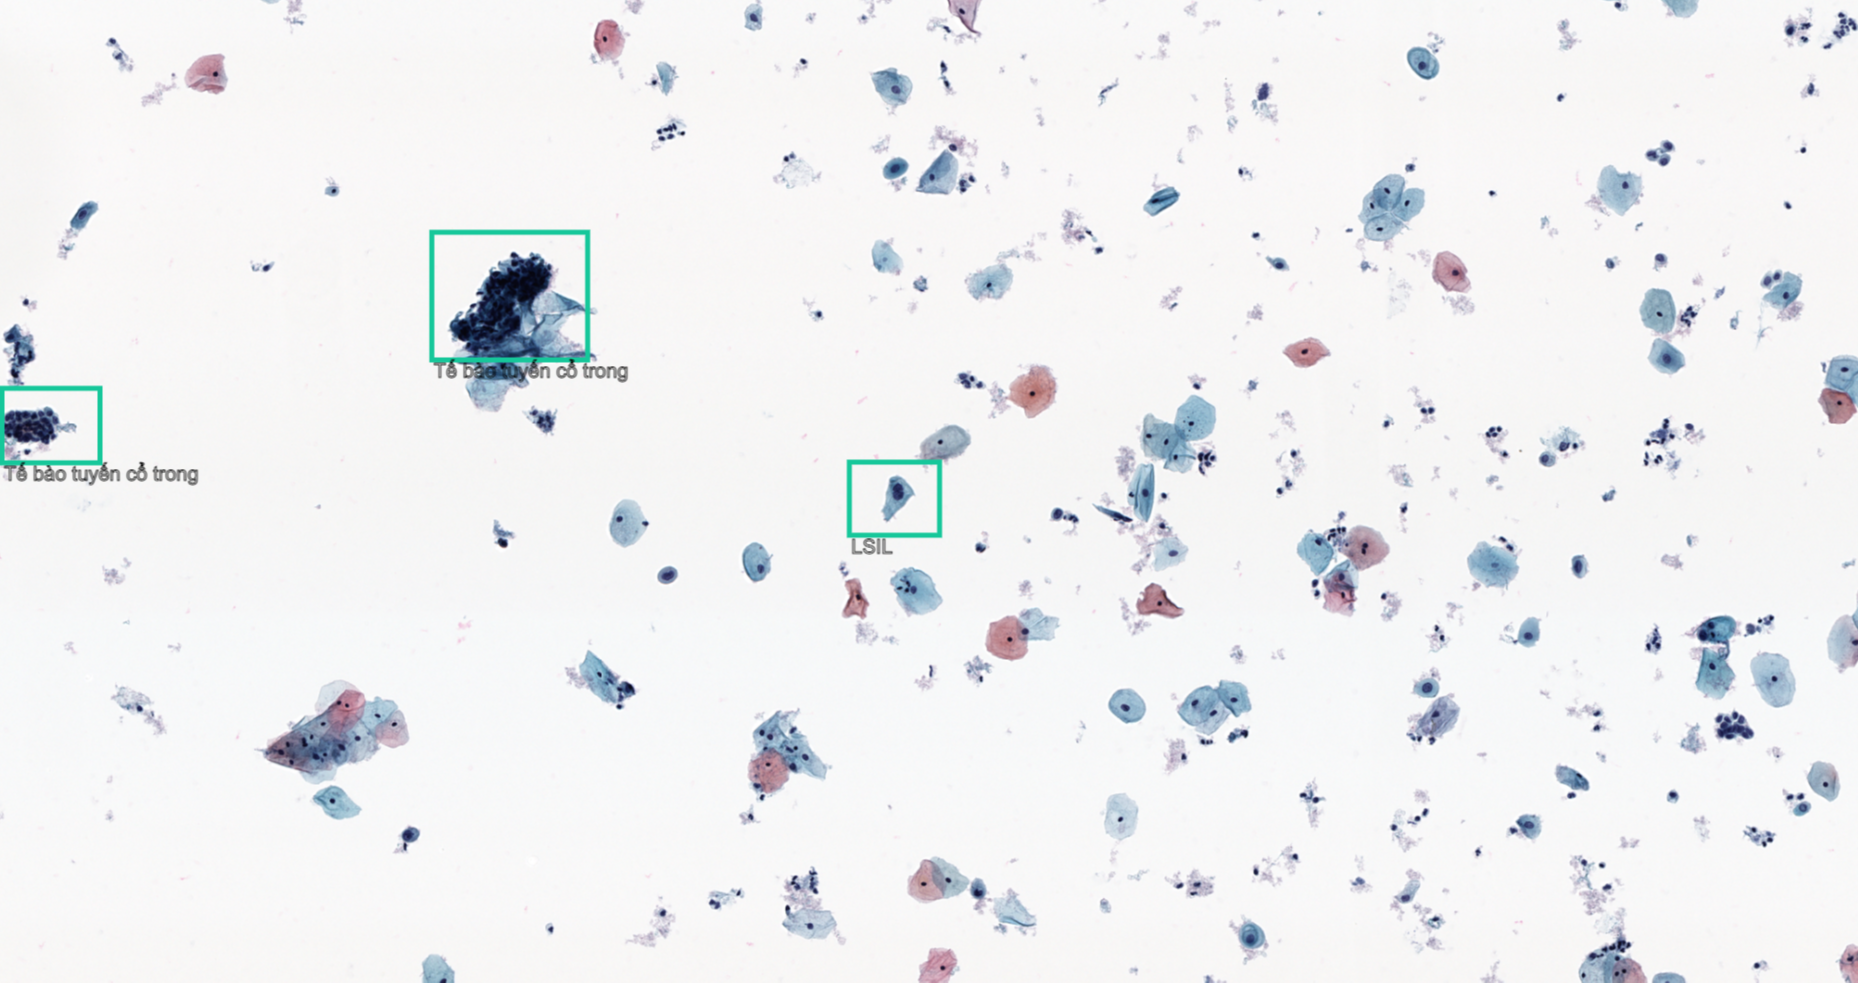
Papanicolaou-stained cervical cytology.
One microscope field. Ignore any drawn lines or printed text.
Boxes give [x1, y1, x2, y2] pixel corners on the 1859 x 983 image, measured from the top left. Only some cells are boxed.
- [2, 389, 101, 463]: endocervical glandular cell(s)
- [432, 233, 588, 360]: endocervical glandular cell(s)
- [614, 531, 740, 616]: LSIL
- [836, 140, 949, 209]: parabasal cell(s)
- [850, 463, 940, 536]: LSIL
- [1534, 533, 1658, 619]: LSIL